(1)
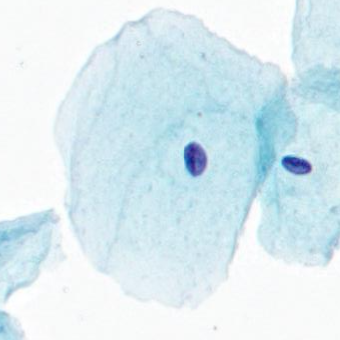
Pap test, light microscopy.
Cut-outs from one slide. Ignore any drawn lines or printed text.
{"finding": "intermediate squamous cell(s)", "category": "normal cellular component"}
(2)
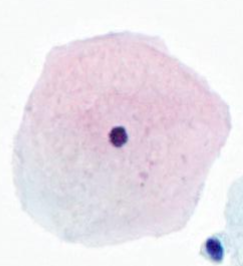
{"finding": "superficial squamous cell(s)", "category": "normal cellular component"}
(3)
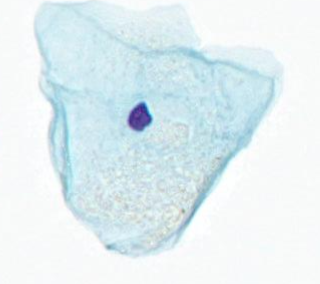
{"finding": "intermediate squamous cell(s)", "category": "normal cellular component"}